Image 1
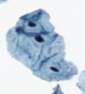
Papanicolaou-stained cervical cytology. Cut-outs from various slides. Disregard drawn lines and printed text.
{"finding": "intermediate squamous cell(s)", "category": "normal cellular component"}
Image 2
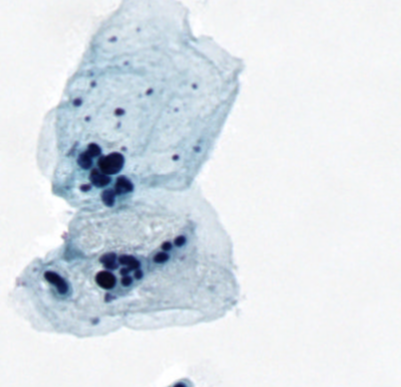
{"finding": "superficial squamous cell(s)", "category": "normal cellular component"}
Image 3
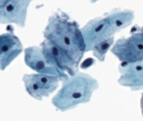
{"finding": "intermediate squamous cell(s)", "category": "normal cellular component"}
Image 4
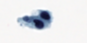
{"finding": "HSIL", "category": "epithelial cell abnormality, squamous"}
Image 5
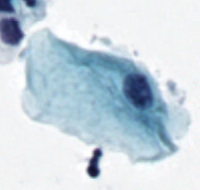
{"finding": "intermediate squamous cell(s)", "category": "normal cellular component"}